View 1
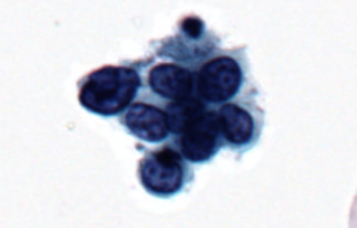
Gynecologic cytology (Pap test).
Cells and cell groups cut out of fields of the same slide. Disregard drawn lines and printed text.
Endocervical adenocarcinoma. Category: epithelial cell abnormality, glandular.
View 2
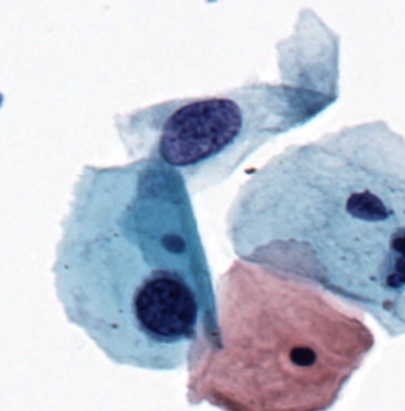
Interpretation: low-grade squamous intraepithelial lesion (LSIL).
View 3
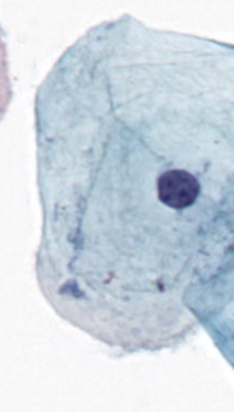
Read as intermediate squamous cell(s).
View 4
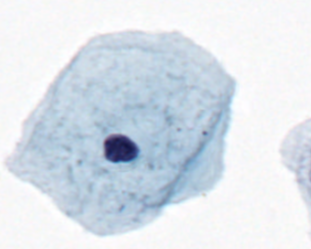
Interpretation: intermediate squamous cell(s).